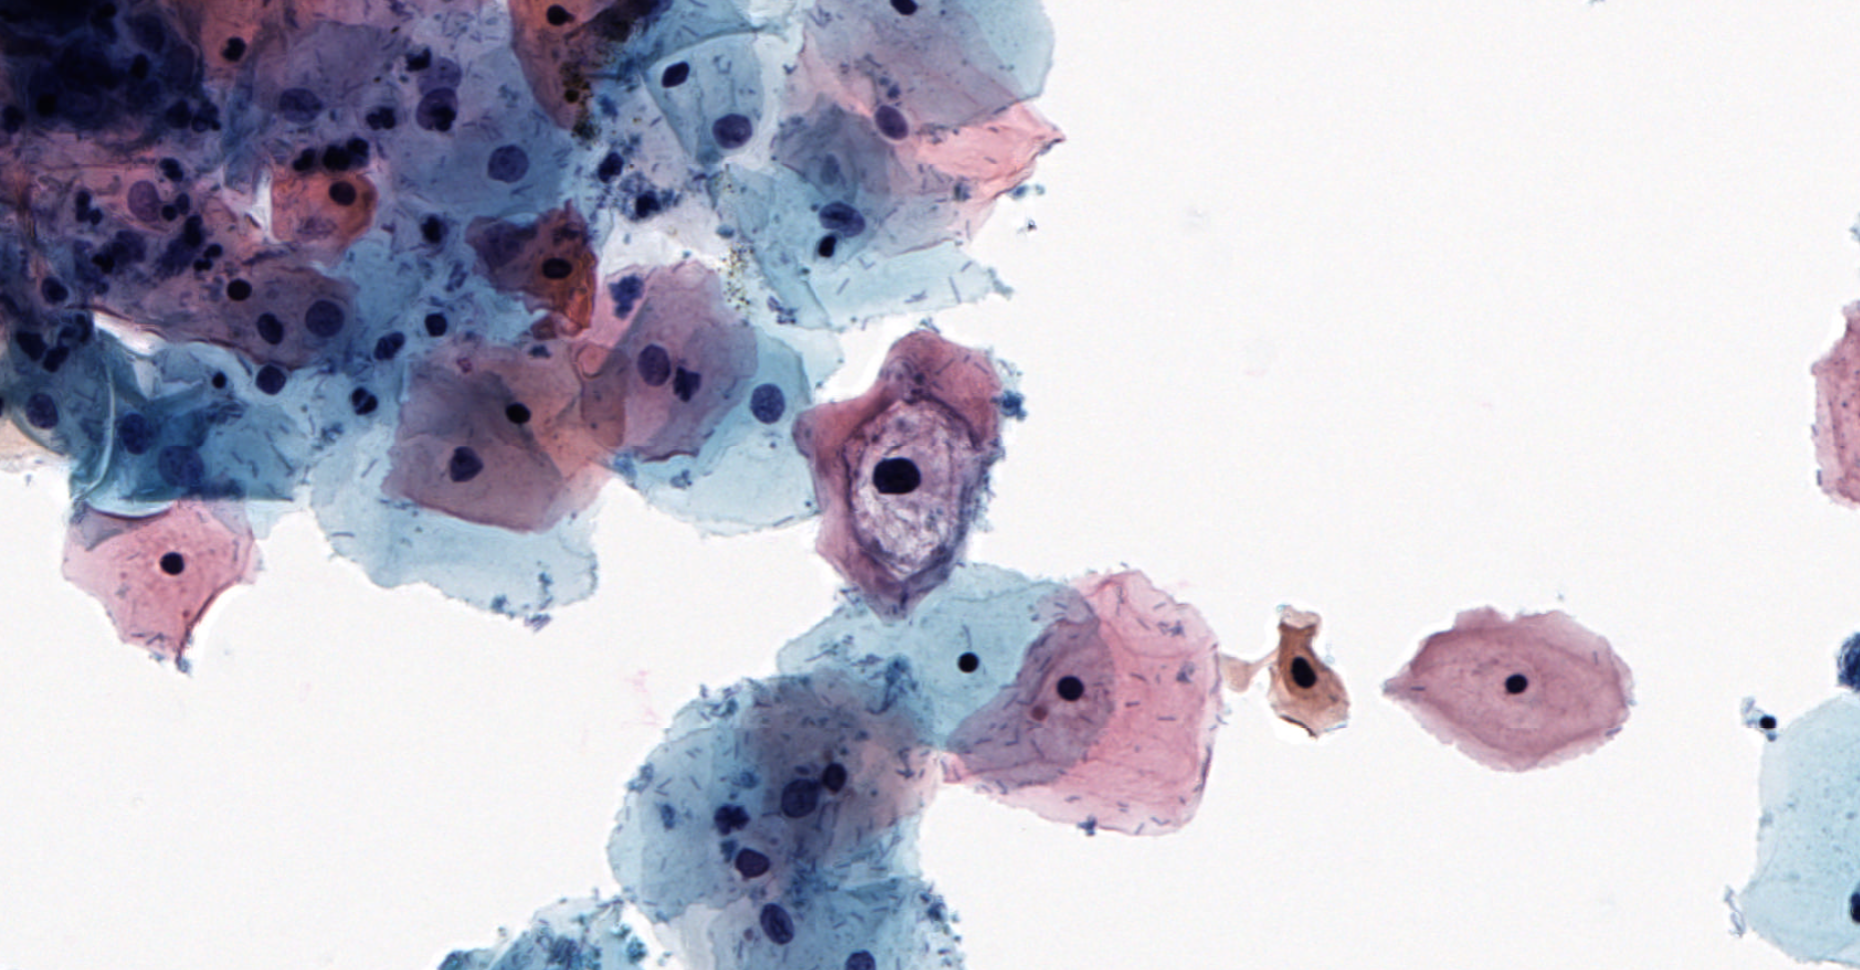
Pap test, light microscopy.
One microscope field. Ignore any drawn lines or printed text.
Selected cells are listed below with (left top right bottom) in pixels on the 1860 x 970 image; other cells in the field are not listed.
- (771 300 1062 672): low-grade squamous intraepithelial lesion (LSIL)